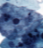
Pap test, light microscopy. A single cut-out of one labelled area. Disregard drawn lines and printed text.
Seen here: Gardnerella vaginalis (category: organism).